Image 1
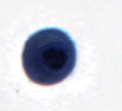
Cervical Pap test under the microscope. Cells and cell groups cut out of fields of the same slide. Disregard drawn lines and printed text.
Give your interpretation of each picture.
Basal cell(s). Category: normal cellular component.
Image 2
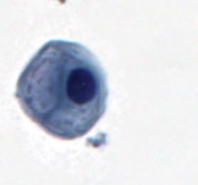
Read as parabasal cell(s).
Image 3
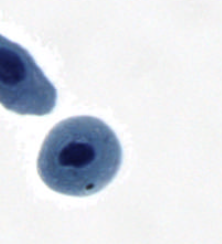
Read as parabasal cell(s).
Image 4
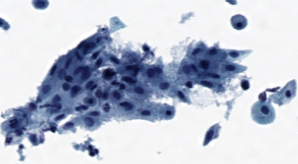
Squamous metaplasia. Category: non-neoplastic finding.